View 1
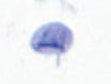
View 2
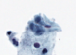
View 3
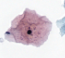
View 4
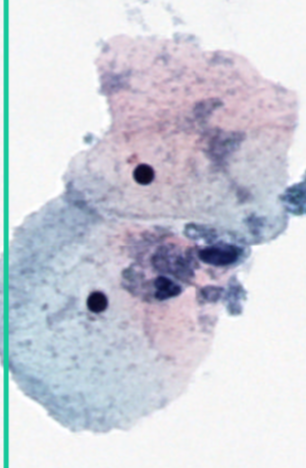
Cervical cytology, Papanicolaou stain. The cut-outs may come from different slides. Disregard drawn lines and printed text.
View 1: lymphocyte(s)
View 2: Trichomonas vaginalis
View 3: superficial squamous cell(s)
View 4: Gardnerella vaginalis